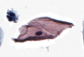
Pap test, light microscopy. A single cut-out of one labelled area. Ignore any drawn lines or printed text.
The finding here is superficial squamous cell(s).